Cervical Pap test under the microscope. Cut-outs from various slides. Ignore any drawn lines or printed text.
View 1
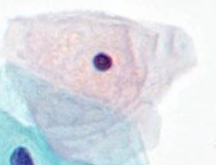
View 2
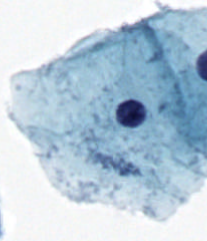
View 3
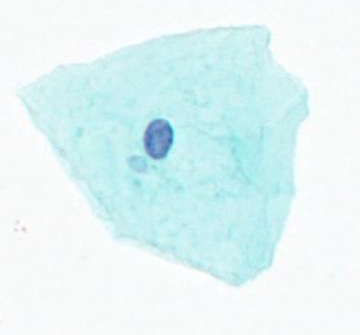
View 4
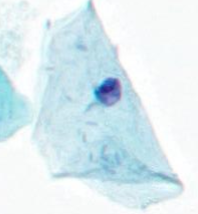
View 1: superficial squamous cell(s)
View 2: intermediate squamous cell(s)
View 3: intermediate squamous cell(s)
View 4: intermediate squamous cell(s)